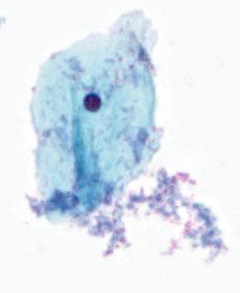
Cervical Pap test under the microscope.
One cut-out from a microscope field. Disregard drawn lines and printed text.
Read as Gardnerella vaginalis.